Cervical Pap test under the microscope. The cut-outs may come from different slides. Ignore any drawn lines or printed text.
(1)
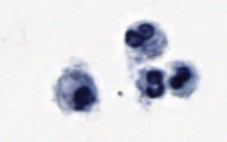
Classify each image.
Interpretation: polymorphonuclear neutrophil(s).
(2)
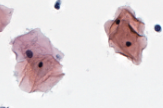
Seen here: superficial squamous cell(s) (category: normal cellular component).
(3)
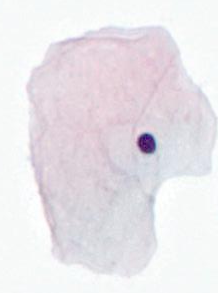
Seen here: superficial squamous cell(s) (category: normal cellular component).